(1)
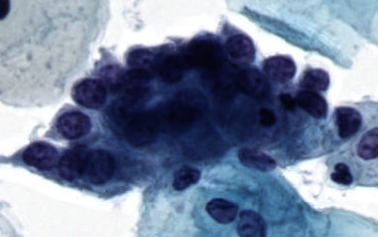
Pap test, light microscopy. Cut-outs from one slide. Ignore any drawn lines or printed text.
Endocervical cell(s). Category: normal cellular component.
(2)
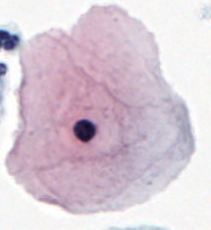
The finding here is superficial squamous cell(s).
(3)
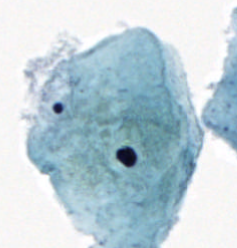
Seen here: superficial squamous cell(s) (category: normal cellular component).
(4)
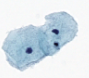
The finding here is superficial squamous cell(s).